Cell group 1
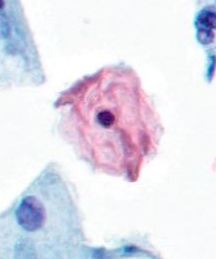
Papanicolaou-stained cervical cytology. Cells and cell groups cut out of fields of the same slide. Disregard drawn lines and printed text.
{"finding": "superficial squamous cell(s)", "category": "normal cellular component"}
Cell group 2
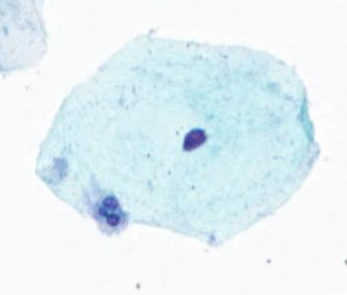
{"finding": "superficial squamous cell(s)", "category": "normal cellular component"}